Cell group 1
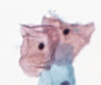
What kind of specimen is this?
Papanicolaou-stained cervical cytology.
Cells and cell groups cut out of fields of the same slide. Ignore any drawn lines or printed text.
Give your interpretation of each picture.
The finding here is superficial squamous cell(s).
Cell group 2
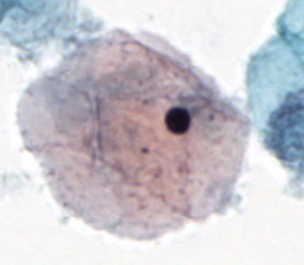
The finding here is superficial squamous cell(s).
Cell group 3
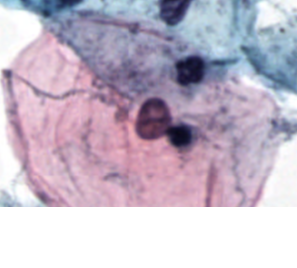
Seen here: superficial squamous cell(s) (category: normal cellular component).